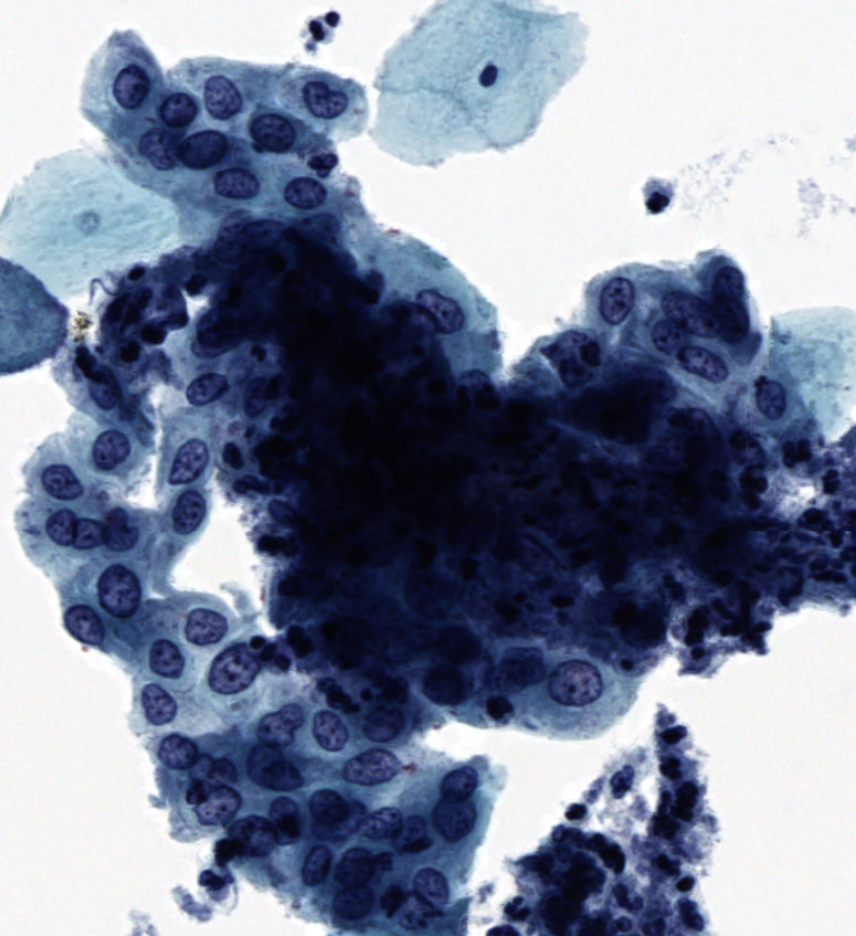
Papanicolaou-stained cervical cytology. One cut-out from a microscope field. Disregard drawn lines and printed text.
Squamous cell(s) with repair. Category: non-neoplastic finding.